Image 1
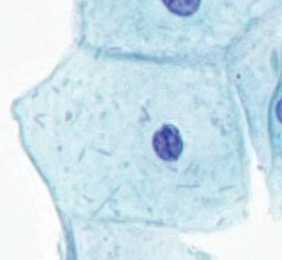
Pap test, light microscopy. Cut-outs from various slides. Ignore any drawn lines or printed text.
{"finding": "superficial squamous cell(s)", "category": "normal cellular component"}
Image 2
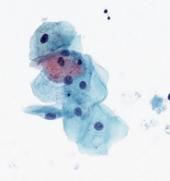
{"finding": "intermediate squamous cell(s)", "category": "normal cellular component"}
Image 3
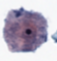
{"finding": "Gardnerella vaginalis", "category": "organism"}
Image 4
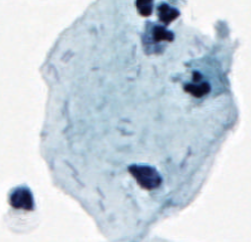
{"finding": "superficial squamous cell(s)", "category": "normal cellular component"}
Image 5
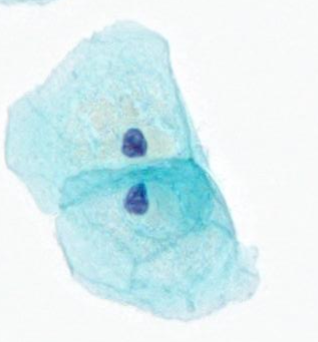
{"finding": "intermediate squamous cell(s)", "category": "normal cellular component"}
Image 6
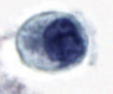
{"finding": "ASC-H", "category": "epithelial cell abnormality, squamous"}